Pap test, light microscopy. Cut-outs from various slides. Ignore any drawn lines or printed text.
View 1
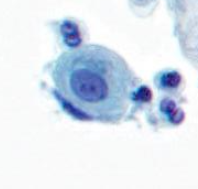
{"finding": "ASC-H", "category": "epithelial cell abnormality, squamous"}
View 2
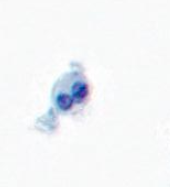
{"finding": "neutrophil(s)"}
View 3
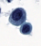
{"finding": "HSIL", "category": "epithelial cell abnormality, squamous"}
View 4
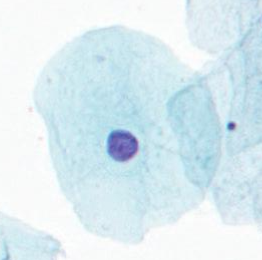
{"finding": "intermediate squamous cell(s)", "category": "normal cellular component"}